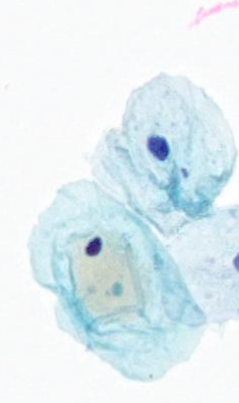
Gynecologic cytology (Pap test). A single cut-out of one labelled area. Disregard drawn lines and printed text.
Superficial squamous cell(s). Category: normal cellular component.